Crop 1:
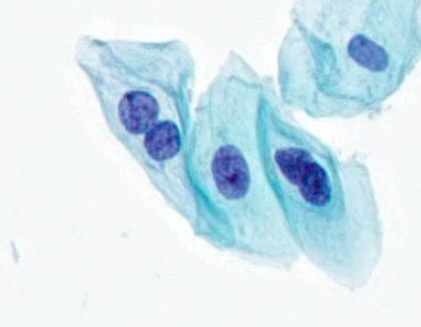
Gynecologic cytology (Pap test).
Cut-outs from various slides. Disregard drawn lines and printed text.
Low-grade squamous intraepithelial lesion (LSIL).
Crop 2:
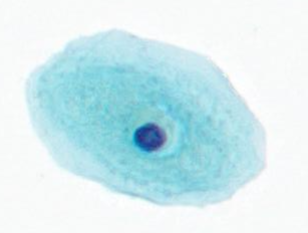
This shows superficial squamous cell(s).